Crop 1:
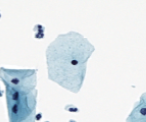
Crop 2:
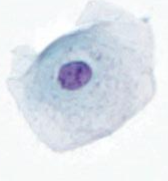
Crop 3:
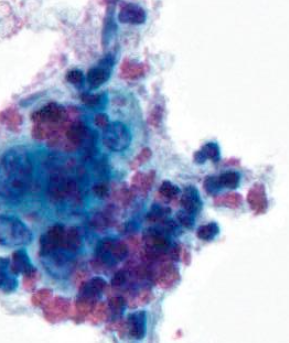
Cervical Pap test under the microscope.
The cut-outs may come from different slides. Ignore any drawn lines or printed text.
{"crop_1": "intermediate squamous cell(s)", "crop_2": "intermediate squamous cell(s)", "crop_3": "neutrophil(s)"}